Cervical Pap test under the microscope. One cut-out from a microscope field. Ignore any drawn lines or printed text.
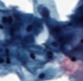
Shift in flora suggestive of bacterial vaginosis. Category: organism.